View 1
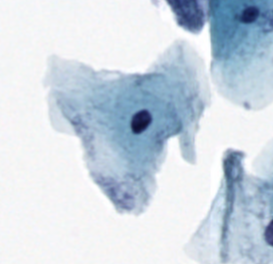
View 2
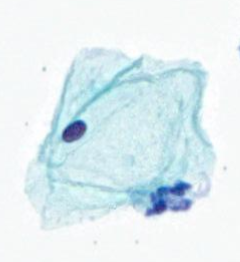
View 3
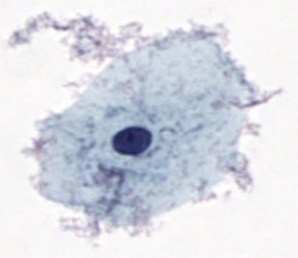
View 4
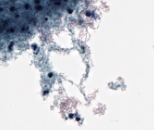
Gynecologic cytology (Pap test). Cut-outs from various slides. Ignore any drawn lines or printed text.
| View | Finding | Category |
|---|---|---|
| 1 | superficial squamous cell(s) | normal cellular component |
| 2 | superficial squamous cell(s) | normal cellular component |
| 3 | intermediate squamous cell(s) | normal cellular component |
| 4 | fungal organisms morphologically consistent with Candida spp. | organism |